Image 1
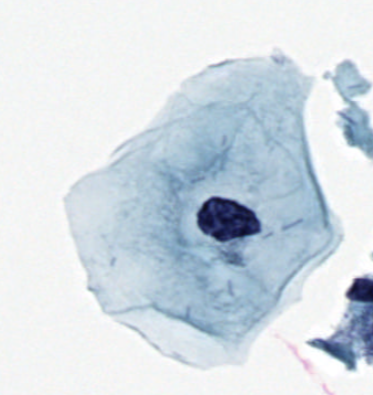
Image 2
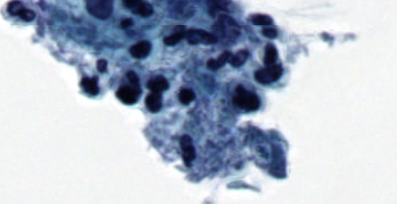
Cervical Pap test under the microscope.
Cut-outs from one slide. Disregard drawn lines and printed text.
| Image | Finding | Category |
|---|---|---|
| 1 | ASC-US | epithelial cell abnormality, squamous |
| 2 | polymorphonuclear neutrophil(s) | - |